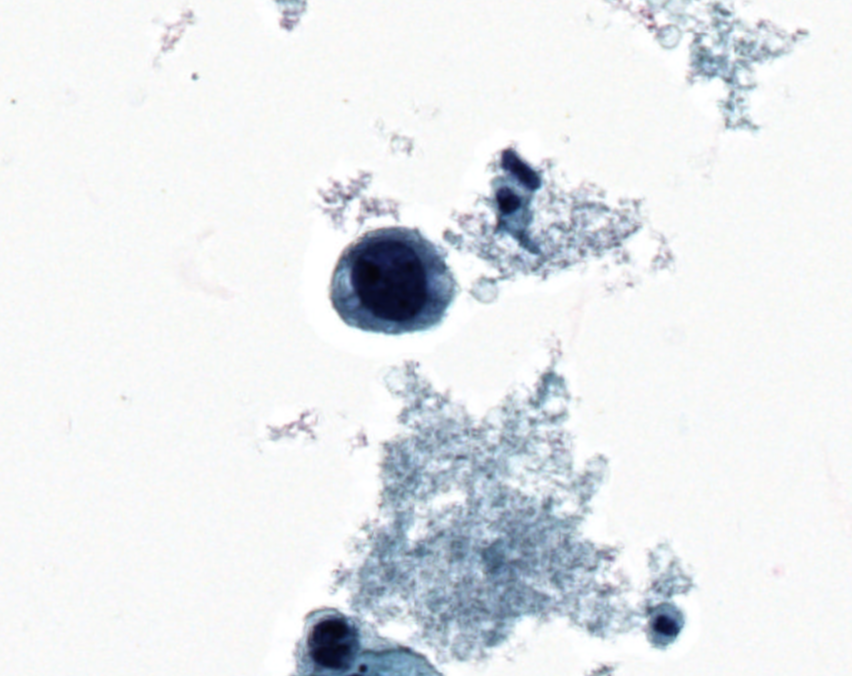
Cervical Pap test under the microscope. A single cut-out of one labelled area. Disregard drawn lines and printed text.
The finding here is atypical endocervical cells, not otherwise specified.